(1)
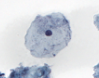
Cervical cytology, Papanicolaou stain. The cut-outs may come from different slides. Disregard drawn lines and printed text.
Finding: Gardnerella vaginalis (shift in flora suggestive of bacterial vaginosis)
Category: organism
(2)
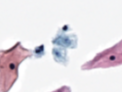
Finding: Trichomonas vaginalis
Category: organism
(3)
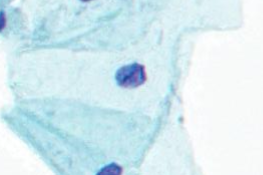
Finding: intermediate squamous cell(s)
Category: normal cellular component
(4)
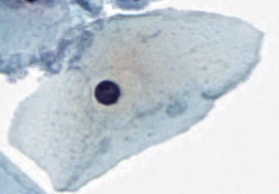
Finding: intermediate squamous cell(s)
Category: normal cellular component
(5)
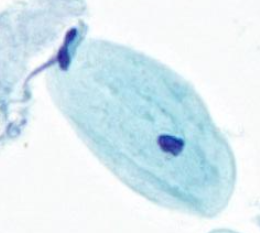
Finding: superficial squamous cell(s)
Category: normal cellular component